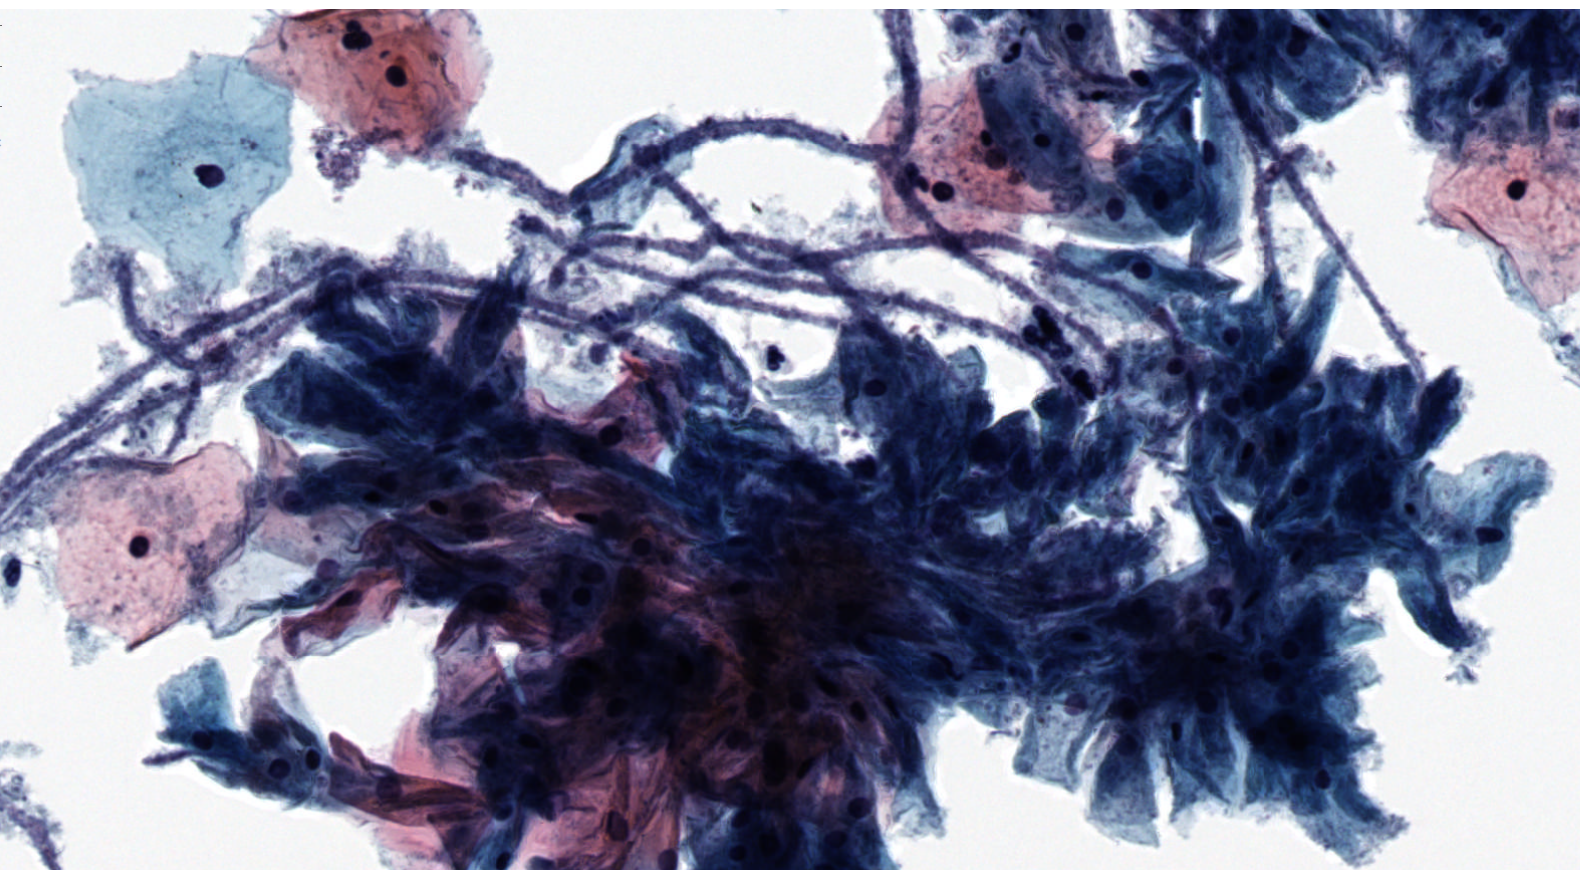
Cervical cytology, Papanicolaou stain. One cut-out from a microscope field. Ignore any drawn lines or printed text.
Finding: fungal organisms morphologically consistent with Candida spp.
Category: organism